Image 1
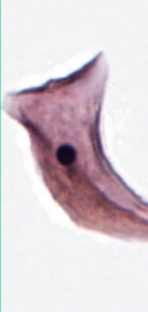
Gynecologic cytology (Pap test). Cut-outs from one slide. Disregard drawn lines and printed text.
{"finding": "superficial squamous cell(s)", "category": "normal cellular component"}
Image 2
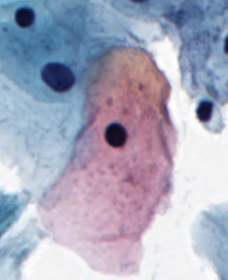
{"finding": "superficial squamous cell(s)", "category": "normal cellular component"}